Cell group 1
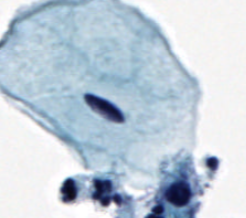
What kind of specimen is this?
Cervical Pap test under the microscope.
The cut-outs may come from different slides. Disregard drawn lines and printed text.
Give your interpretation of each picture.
Superficial squamous cell(s). Category: normal cellular component.
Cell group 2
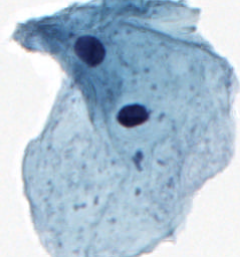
Interpretation: superficial squamous cell(s).
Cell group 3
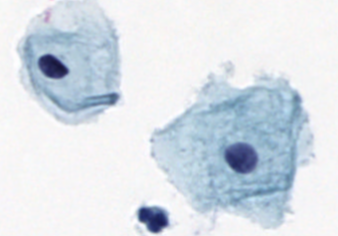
Intermediate squamous cell(s).
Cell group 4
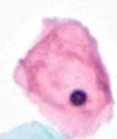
Interpretation: superficial squamous cell(s).
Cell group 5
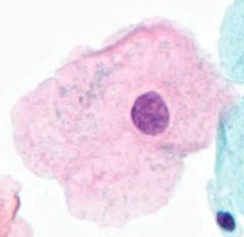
This shows superficial squamous cell(s).
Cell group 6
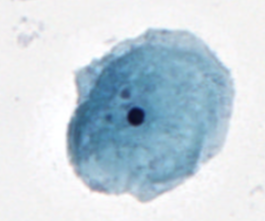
This shows superficial squamous cell(s).